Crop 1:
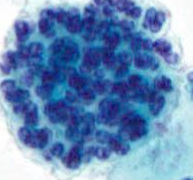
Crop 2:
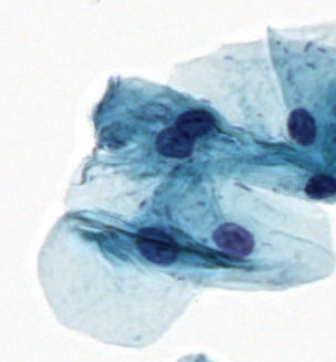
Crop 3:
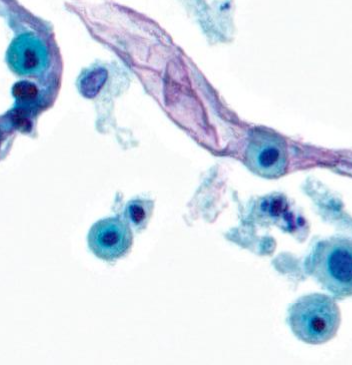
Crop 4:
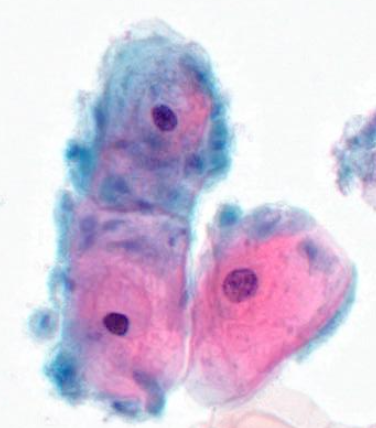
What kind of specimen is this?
Pap test, light microscopy.
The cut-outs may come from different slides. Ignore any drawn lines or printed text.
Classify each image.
Crop 1: neutrophil(s)
Crop 2: intermediate squamous cell(s)
Crop 3: parabasal cell(s)
Crop 4: Trichomonas vaginalis